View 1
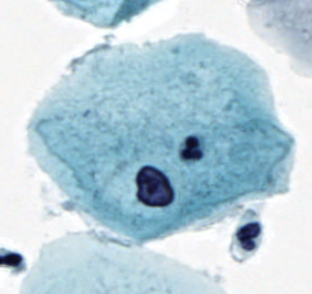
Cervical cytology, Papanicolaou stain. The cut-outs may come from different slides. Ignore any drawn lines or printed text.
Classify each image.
This shows intermediate squamous cell(s).
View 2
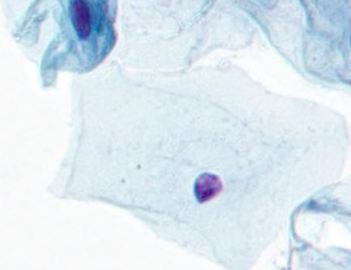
Seen here: intermediate squamous cell(s) (category: normal cellular component).
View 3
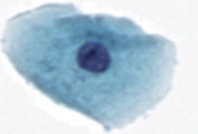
Intermediate squamous cell(s). Category: normal cellular component.
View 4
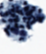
This shows polymorphonuclear neutrophil(s).
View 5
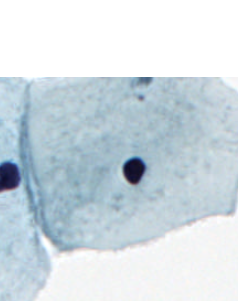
This shows superficial squamous cell(s).
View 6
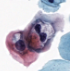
LSIL. Category: epithelial cell abnormality, squamous.
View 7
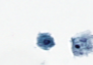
Read as shift in flora suggestive of bacterial vaginosis.
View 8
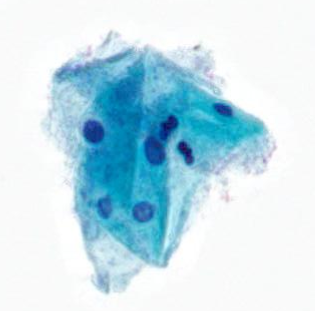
Trichomonas vaginalis. Category: organism.